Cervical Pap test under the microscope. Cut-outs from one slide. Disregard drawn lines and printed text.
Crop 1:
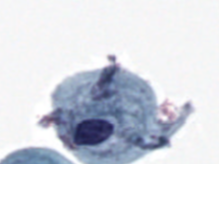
Finding: squamous metaplasia
Category: non-neoplastic finding
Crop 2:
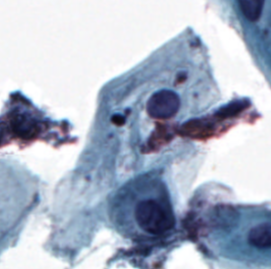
Finding: intermediate squamous cell(s)
Category: normal cellular component
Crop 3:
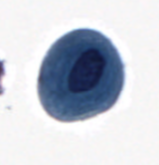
Finding: squamous metaplasia
Category: non-neoplastic finding
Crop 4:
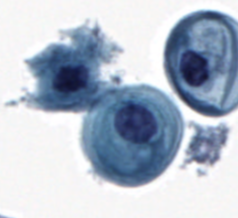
Finding: atypical squamous cells of undetermined significance (ASC-US)
Category: epithelial cell abnormality, squamous
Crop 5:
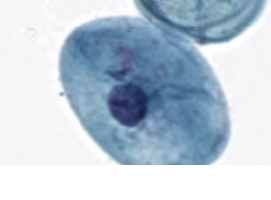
Finding: squamous metaplasia
Category: non-neoplastic finding